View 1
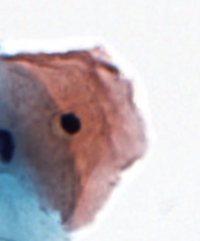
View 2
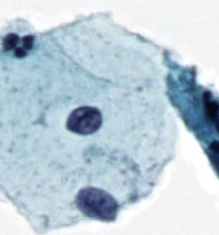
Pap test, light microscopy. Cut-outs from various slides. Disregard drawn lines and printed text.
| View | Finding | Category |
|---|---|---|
| 1 | superficial squamous cell(s) | normal cellular component |
| 2 | intermediate squamous cell(s) | normal cellular component |